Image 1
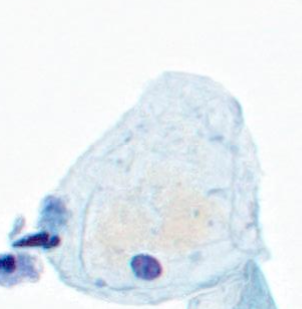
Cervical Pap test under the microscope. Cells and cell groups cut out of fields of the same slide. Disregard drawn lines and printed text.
{"finding": "superficial squamous cell(s)", "category": "normal cellular component"}
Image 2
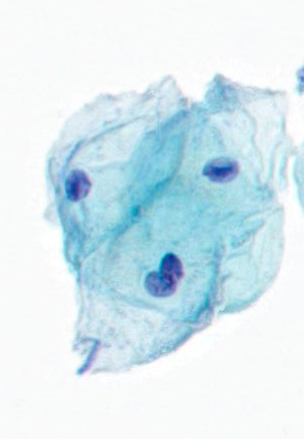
{"finding": "intermediate squamous cell(s)", "category": "normal cellular component"}
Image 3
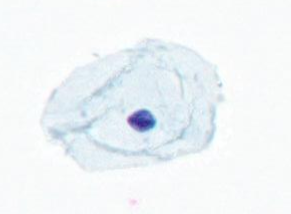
{"finding": "superficial squamous cell(s)", "category": "normal cellular component"}
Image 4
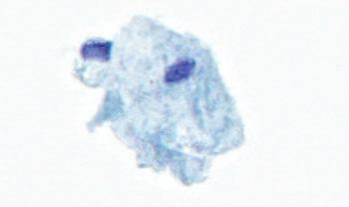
{"finding": "intermediate squamous cell(s)", "category": "normal cellular component"}
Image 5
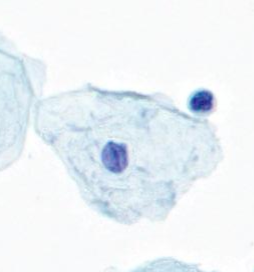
{"finding": "intermediate squamous cell(s)", "category": "normal cellular component"}
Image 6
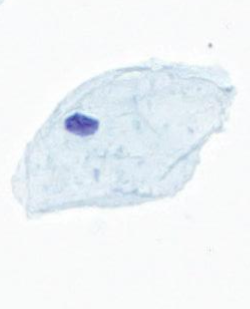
{"finding": "superficial squamous cell(s)", "category": "normal cellular component"}